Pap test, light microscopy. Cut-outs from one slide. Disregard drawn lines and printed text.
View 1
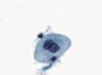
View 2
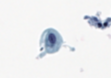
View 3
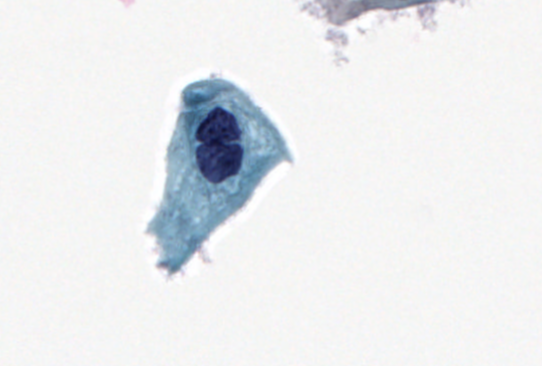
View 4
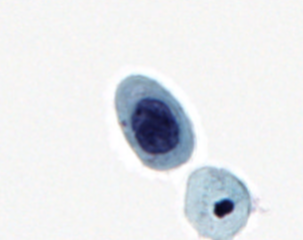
{"view_1": "LSIL", "view_2": "ASC-US", "view_3": "LSIL", "view_4": "HSIL"}